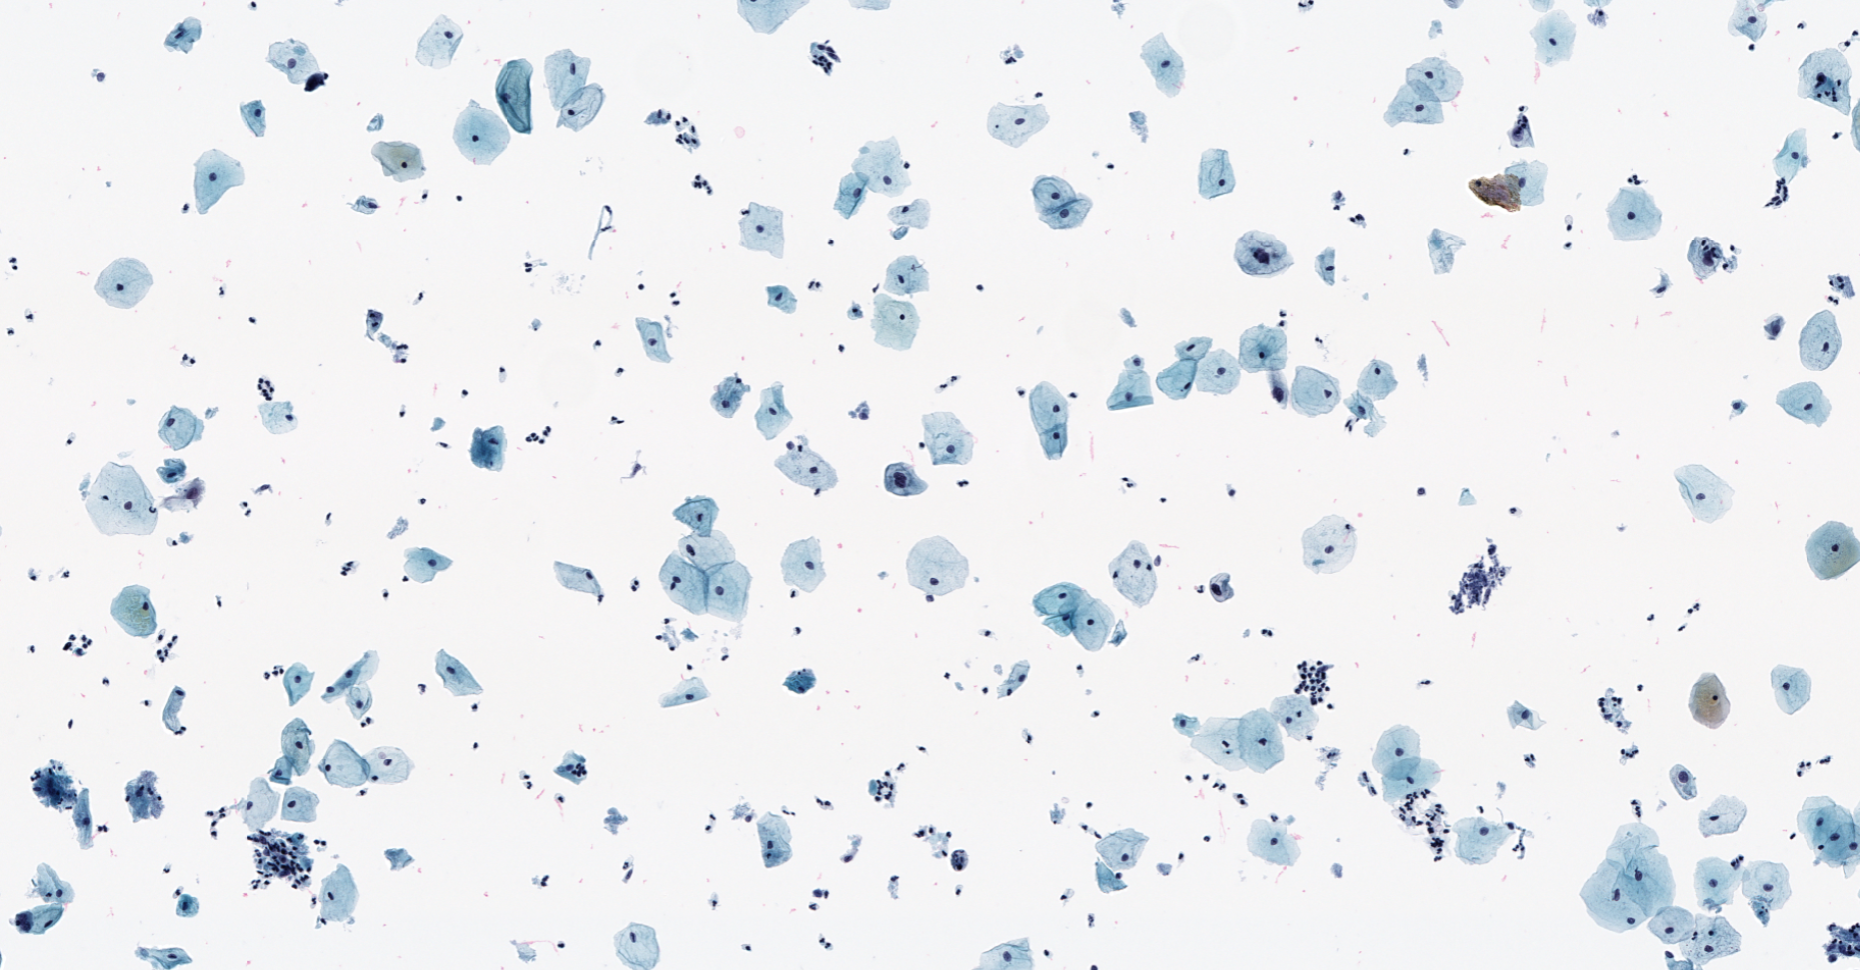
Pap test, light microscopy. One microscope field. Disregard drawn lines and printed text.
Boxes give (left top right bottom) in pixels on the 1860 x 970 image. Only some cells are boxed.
ASC-US at (861 429 968 510)